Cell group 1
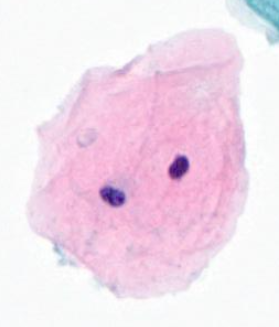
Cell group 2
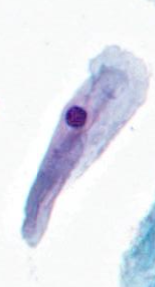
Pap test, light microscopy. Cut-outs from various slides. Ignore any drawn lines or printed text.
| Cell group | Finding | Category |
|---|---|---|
| 1 | superficial squamous cell(s) | normal cellular component |
| 2 | superficial squamous cell(s) | normal cellular component |